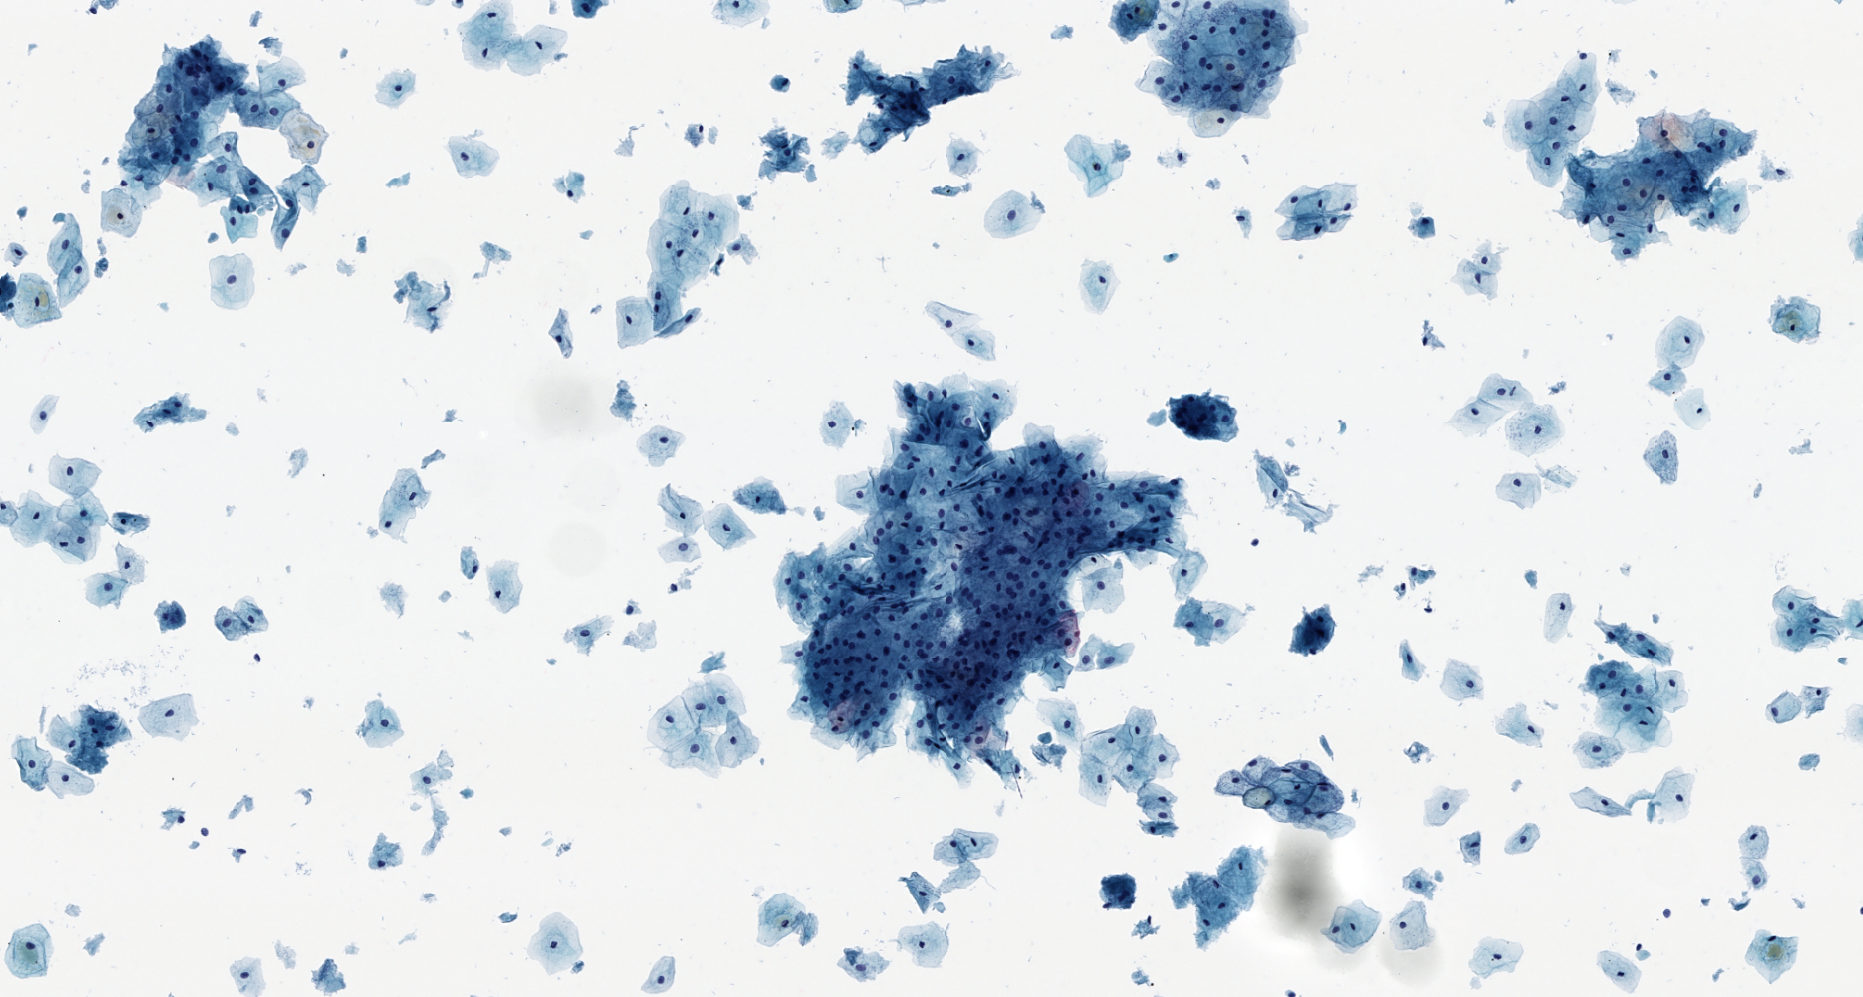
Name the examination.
Gynecologic cytology (Pap test).
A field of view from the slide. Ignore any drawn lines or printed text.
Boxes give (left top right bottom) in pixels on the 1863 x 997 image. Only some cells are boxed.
1. Intermediate squamous cell(s): (625 651 806 809)
2. Fungal organisms morphologically consistent with Candida spp.: (968 706 1054 821)
3. Superficial squamous cell(s): (1444 341 1588 533)